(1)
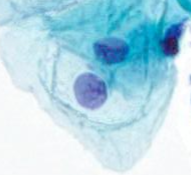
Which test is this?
Gynecologic cytology (Pap test).
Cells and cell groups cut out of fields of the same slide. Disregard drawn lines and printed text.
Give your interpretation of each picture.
Seen here: atypical squamous cells of undetermined significance (ASC-US) (category: epithelial cell abnormality, squamous).
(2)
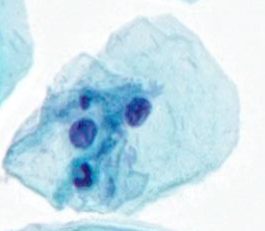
This shows intermediate squamous cell(s).
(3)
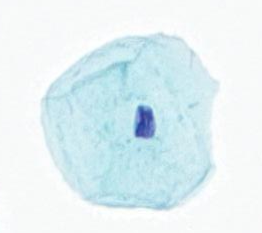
This shows intermediate squamous cell(s).
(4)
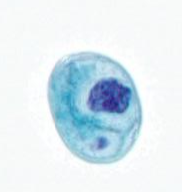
Low-grade squamous intraepithelial lesion (LSIL). Category: epithelial cell abnormality, squamous.
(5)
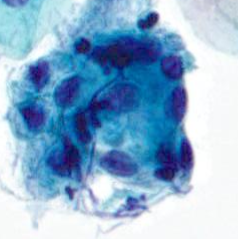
Interpretation: endocervical cell(s).
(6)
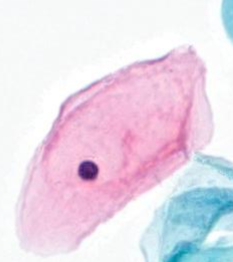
This shows superficial squamous cell(s).
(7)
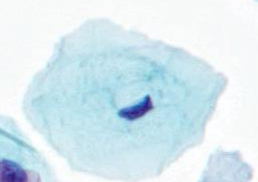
The finding here is superficial squamous cell(s).
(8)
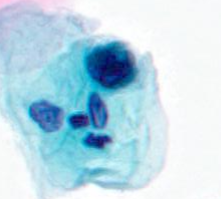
The finding here is atypical squamous cells of undetermined significance (ASC-US).